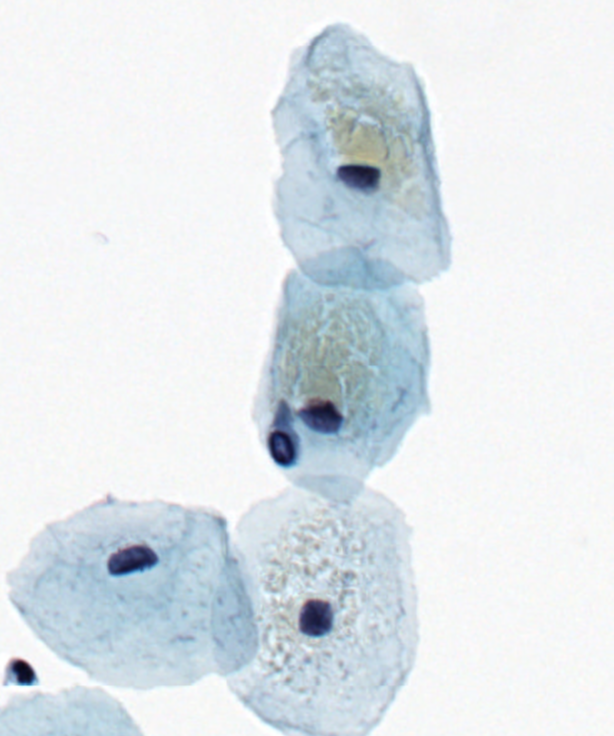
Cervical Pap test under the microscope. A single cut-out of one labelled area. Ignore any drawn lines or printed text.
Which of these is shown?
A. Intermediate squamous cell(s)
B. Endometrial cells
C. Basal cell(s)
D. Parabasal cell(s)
A. Intermediate squamous cell(s)